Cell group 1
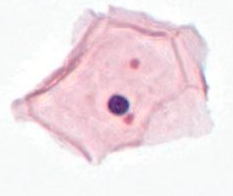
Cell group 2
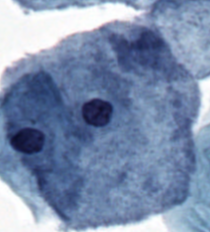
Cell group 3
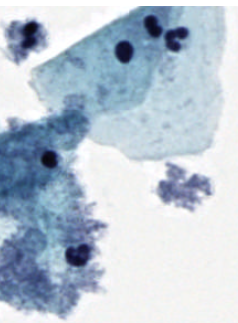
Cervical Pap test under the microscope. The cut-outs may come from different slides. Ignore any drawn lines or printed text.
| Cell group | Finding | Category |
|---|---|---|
| 1 | superficial squamous cell(s) | normal cellular component |
| 2 | Gardnerella vaginalis | organism |
| 3 | superficial squamous cell(s) | normal cellular component |